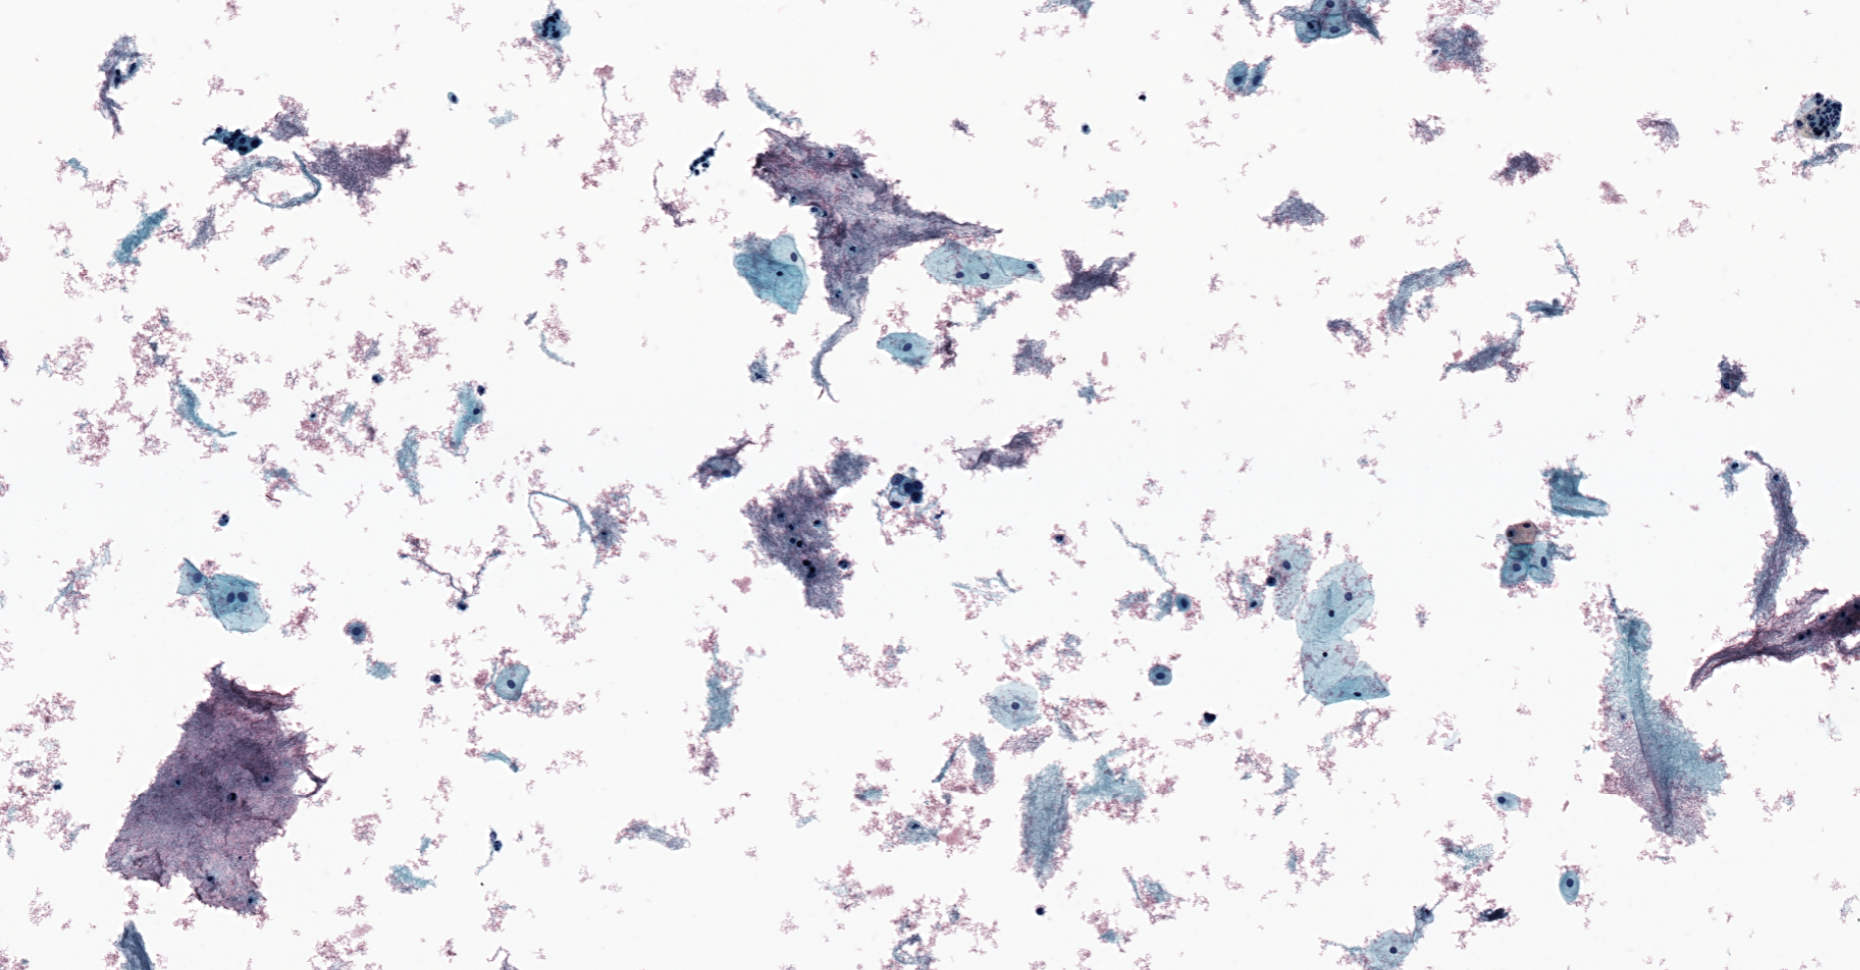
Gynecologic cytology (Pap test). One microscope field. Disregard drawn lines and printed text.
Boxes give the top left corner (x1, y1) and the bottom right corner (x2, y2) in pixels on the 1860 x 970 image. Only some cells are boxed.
Endocervical adenocarcinoma at x1=828, y1=432, x2=983, y2=561
Squamous metaplasia at x1=1487, y1=785, x2=1554, y2=831
Parabasal cell(s) at x1=1556, y1=847, x2=1600, y2=925